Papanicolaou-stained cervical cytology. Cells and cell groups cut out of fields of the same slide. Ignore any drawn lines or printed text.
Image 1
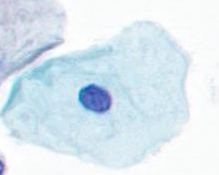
Finding: intermediate squamous cell(s)
Category: normal cellular component
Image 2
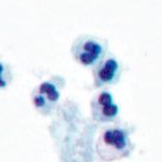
Finding: polymorphonuclear neutrophil(s)
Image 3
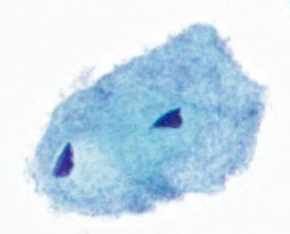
Finding: Gardnerella vaginalis
Category: organism